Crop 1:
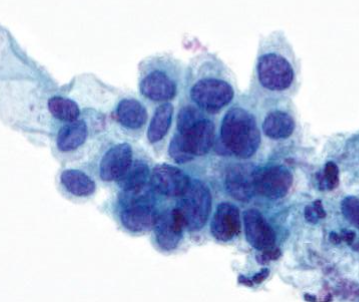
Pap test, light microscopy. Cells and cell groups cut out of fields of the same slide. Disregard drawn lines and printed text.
Finding: HSIL
Category: epithelial cell abnormality, squamous
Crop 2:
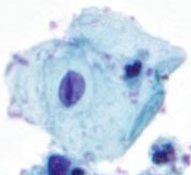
Finding: intermediate squamous cell(s)
Category: normal cellular component
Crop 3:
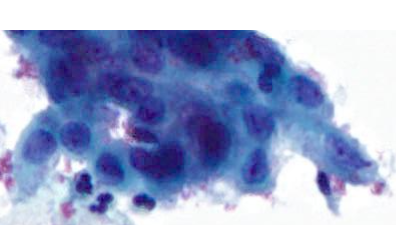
Finding: atypical squamous cells, cannot exclude HSIL (ASC-H)
Category: epithelial cell abnormality, squamous